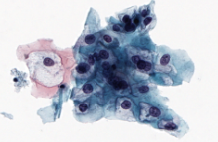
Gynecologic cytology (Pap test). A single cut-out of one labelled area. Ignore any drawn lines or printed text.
Low-grade squamous intraepithelial lesion (LSIL).